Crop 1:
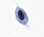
Cervical Pap test under the microscope.
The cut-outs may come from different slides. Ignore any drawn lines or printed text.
The finding here is high-grade squamous intraepithelial lesion (HSIL).
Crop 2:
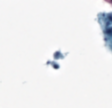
Read as Trichomonas vaginalis.
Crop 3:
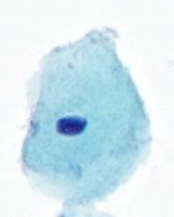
Read as intermediate squamous cell(s).